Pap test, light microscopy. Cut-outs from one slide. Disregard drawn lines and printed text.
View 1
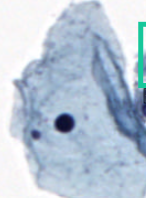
Finding: superficial squamous cell(s)
Category: normal cellular component
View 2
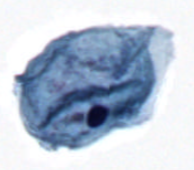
Finding: superficial squamous cell(s)
Category: normal cellular component
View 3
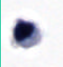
Finding: neutrophil(s)
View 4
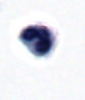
Finding: neutrophil(s)
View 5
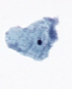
Finding: superficial squamous cell(s)
Category: normal cellular component